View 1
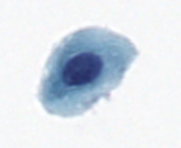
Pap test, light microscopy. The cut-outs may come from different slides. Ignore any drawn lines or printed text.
The finding here is squamous metaplasia.
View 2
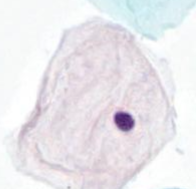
The finding here is superficial squamous cell(s).
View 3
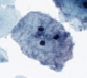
Gardnerella vaginalis. Category: organism.
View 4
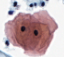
This shows superficial squamous cell(s).
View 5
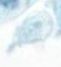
The finding here is Trichomonas vaginalis.
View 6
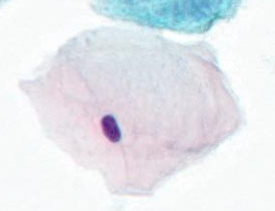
Seen here: superficial squamous cell(s) (category: normal cellular component).
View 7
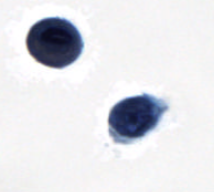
Read as basal cell(s).
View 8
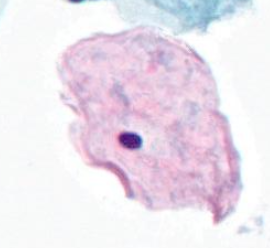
The finding here is superficial squamous cell(s).